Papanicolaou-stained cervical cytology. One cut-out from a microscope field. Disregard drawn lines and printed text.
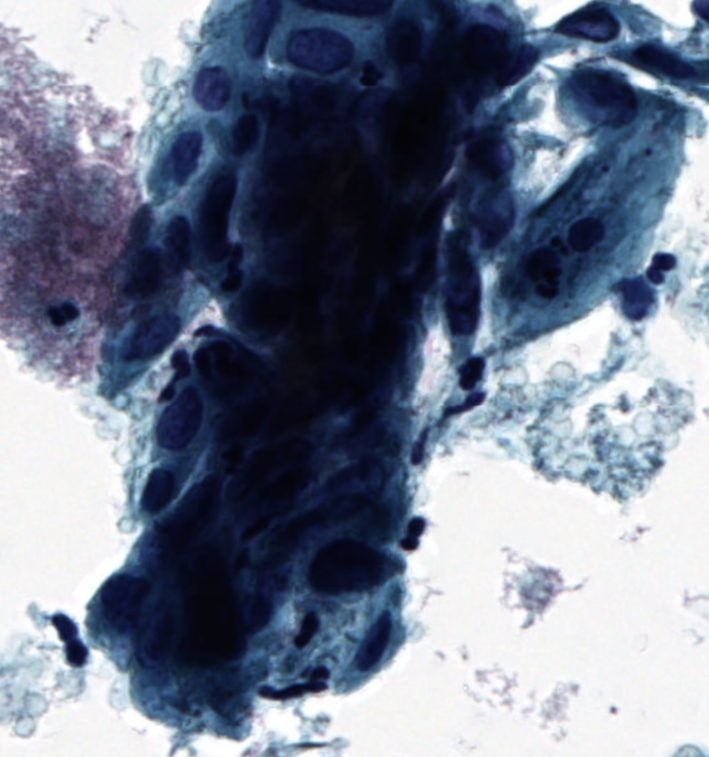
ASC-H. Category: epithelial cell abnormality, squamous.